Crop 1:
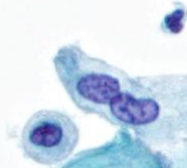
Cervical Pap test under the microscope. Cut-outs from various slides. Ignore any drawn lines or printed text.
{"finding": "ASC-H", "category": "epithelial cell abnormality, squamous"}
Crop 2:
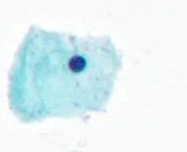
{"finding": "superficial squamous cell(s)", "category": "normal cellular component"}